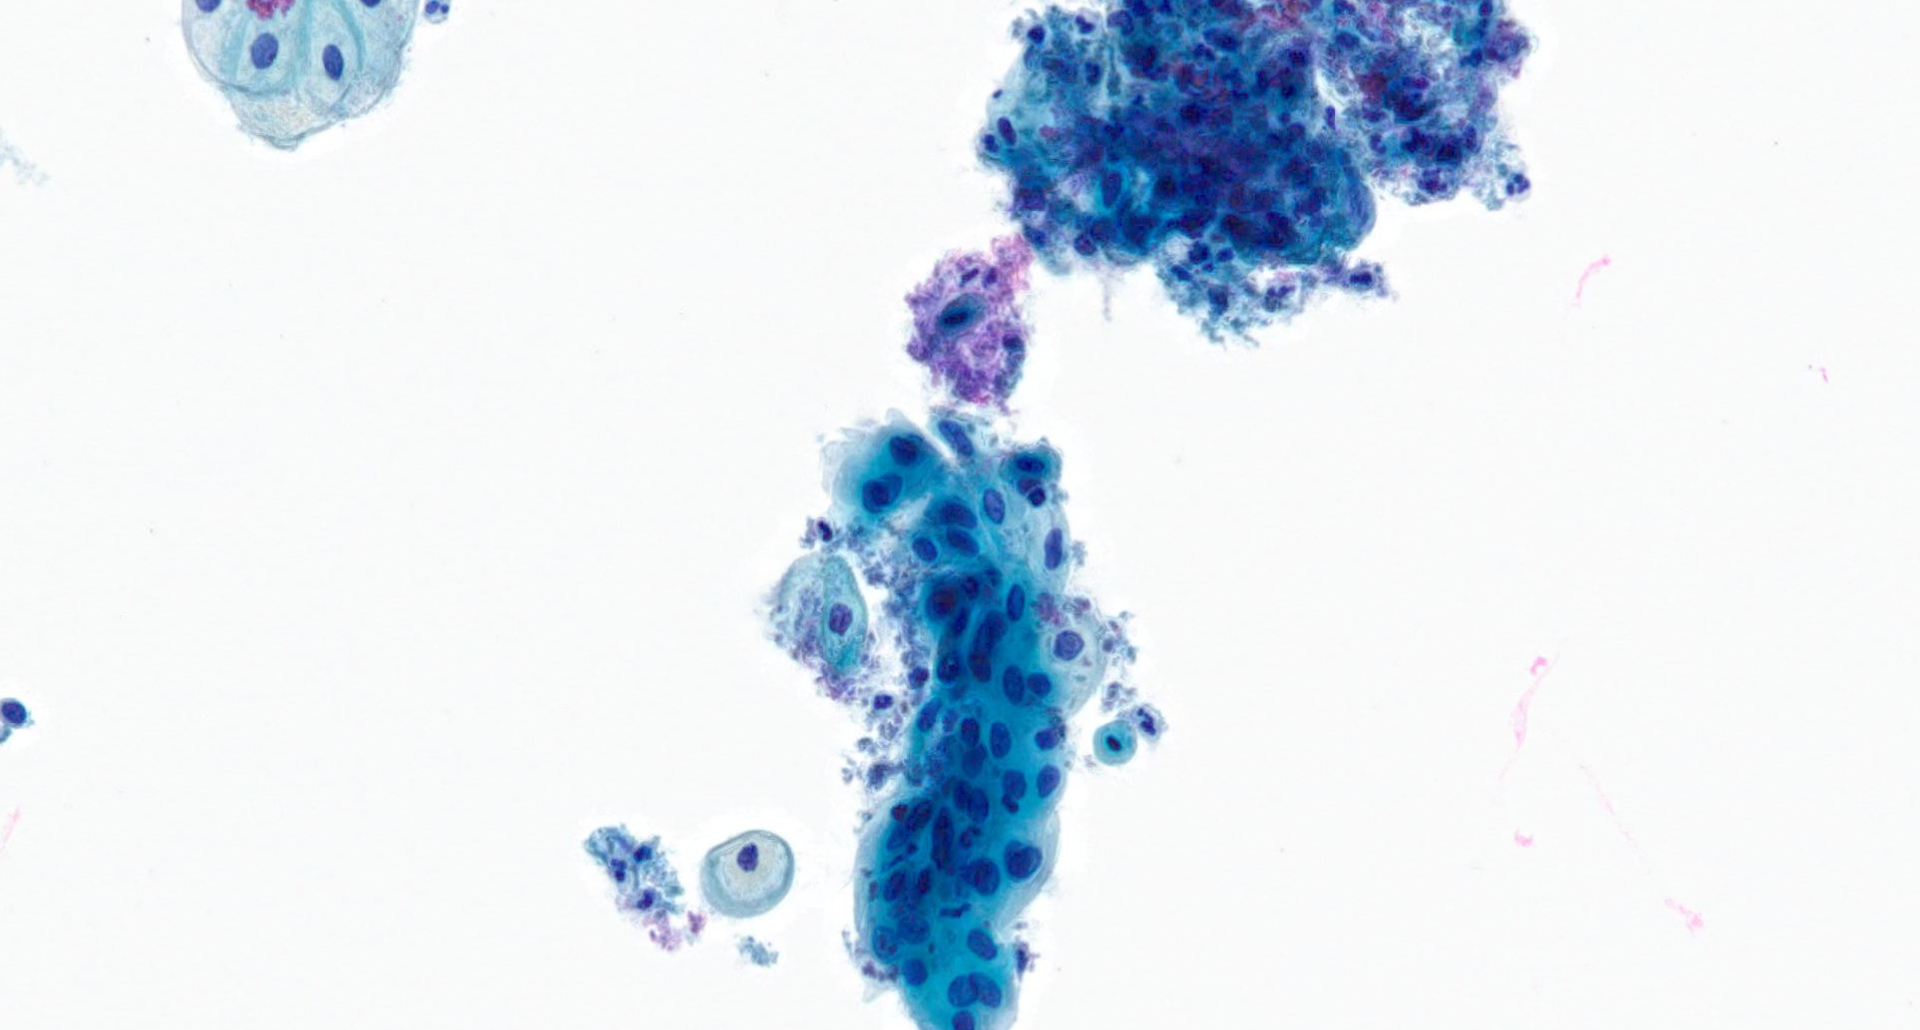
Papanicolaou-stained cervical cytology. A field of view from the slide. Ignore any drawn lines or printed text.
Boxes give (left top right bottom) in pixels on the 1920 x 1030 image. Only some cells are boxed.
Squamous cell(s) with a perinuclear halo at (670 811 834 926)
Gardnerella vaginalis (shift in flora suggestive of bacterial vaginosis) at (751 536 888 715)
Squamous metaplasia at (820 386 1133 1030)